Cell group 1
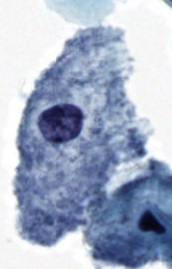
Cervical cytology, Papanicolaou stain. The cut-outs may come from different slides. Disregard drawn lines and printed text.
Read as ASC-US.
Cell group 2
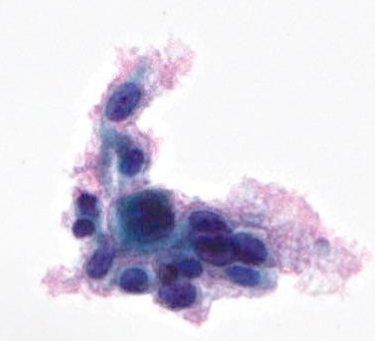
Read as squamous cell carcinoma (SCC).
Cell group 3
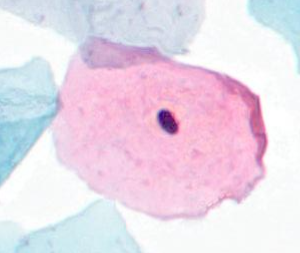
This shows superficial squamous cell(s).
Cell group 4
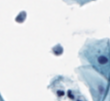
This shows Trichomonas vaginalis.